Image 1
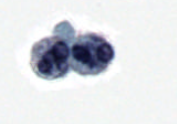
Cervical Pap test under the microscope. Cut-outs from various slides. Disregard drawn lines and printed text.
This shows neutrophil(s).
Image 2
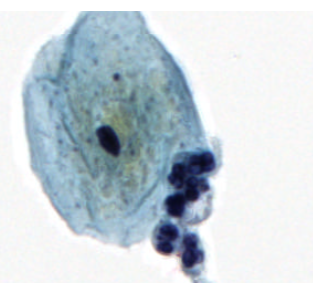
Superficial squamous cell(s). Category: normal cellular component.
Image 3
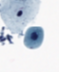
Squamous metaplasia.
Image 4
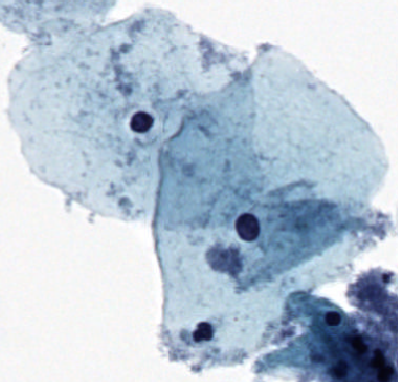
Read as intermediate squamous cell(s).
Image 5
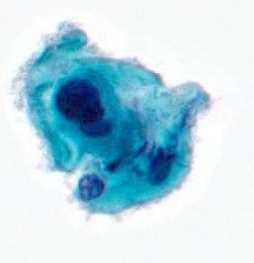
Interpretation: LSIL.